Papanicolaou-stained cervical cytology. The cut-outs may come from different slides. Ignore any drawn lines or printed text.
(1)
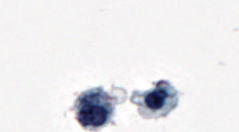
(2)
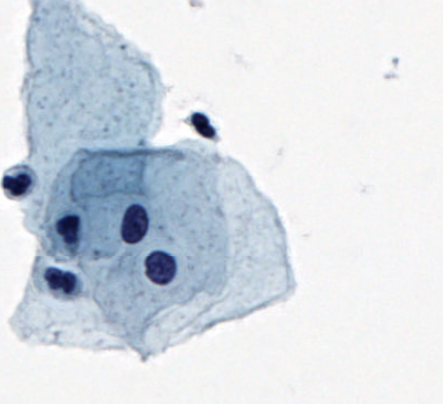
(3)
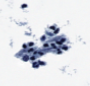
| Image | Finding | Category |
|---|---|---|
| 1 | neutrophil(s) | - |
| 2 | intermediate squamous cell(s) | normal cellular component |
| 3 | neutrophil(s) | - |